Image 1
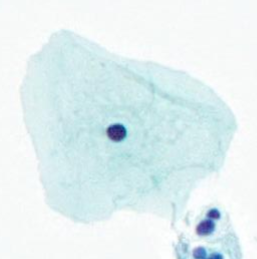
Cervical cytology, Papanicolaou stain.
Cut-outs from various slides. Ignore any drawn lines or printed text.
Seen here: superficial squamous cell(s) (category: normal cellular component).
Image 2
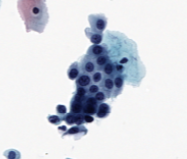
Seen here: squamous metaplasia (category: non-neoplastic finding).
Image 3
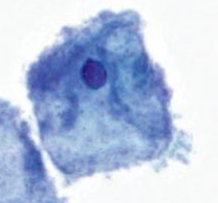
Seen here: Gardnerella vaginalis (shift in flora suggestive of bacterial vaginosis) (category: organism).
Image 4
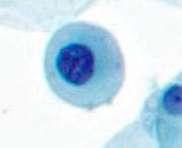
Squamous metaplasia.
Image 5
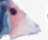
Interpretation: keratotic change.